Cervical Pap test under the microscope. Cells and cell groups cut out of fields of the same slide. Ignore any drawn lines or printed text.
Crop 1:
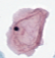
Finding: superficial squamous cell(s)
Category: normal cellular component
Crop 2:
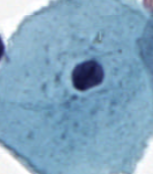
Finding: intermediate squamous cell(s)
Category: normal cellular component
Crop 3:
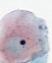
Finding: superficial squamous cell(s)
Category: normal cellular component
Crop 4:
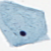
Finding: superficial squamous cell(s)
Category: normal cellular component
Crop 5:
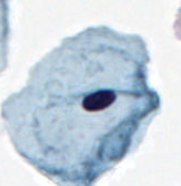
Finding: intermediate squamous cell(s)
Category: normal cellular component
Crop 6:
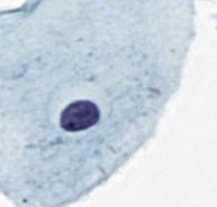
Finding: intermediate squamous cell(s)
Category: normal cellular component
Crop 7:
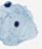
Finding: superficial squamous cell(s)
Category: normal cellular component
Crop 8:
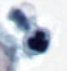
Finding: neutrophil(s)